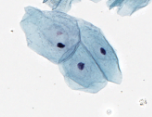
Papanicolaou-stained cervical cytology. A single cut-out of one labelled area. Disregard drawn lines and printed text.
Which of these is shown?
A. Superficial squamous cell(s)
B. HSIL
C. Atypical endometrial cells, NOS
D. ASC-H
A. Superficial squamous cell(s)